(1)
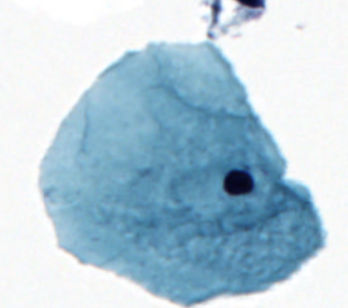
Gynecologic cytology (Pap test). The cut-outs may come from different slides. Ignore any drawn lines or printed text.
Finding: superficial squamous cell(s)
Category: normal cellular component
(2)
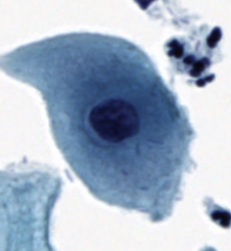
Finding: squamous metaplasia
Category: non-neoplastic finding